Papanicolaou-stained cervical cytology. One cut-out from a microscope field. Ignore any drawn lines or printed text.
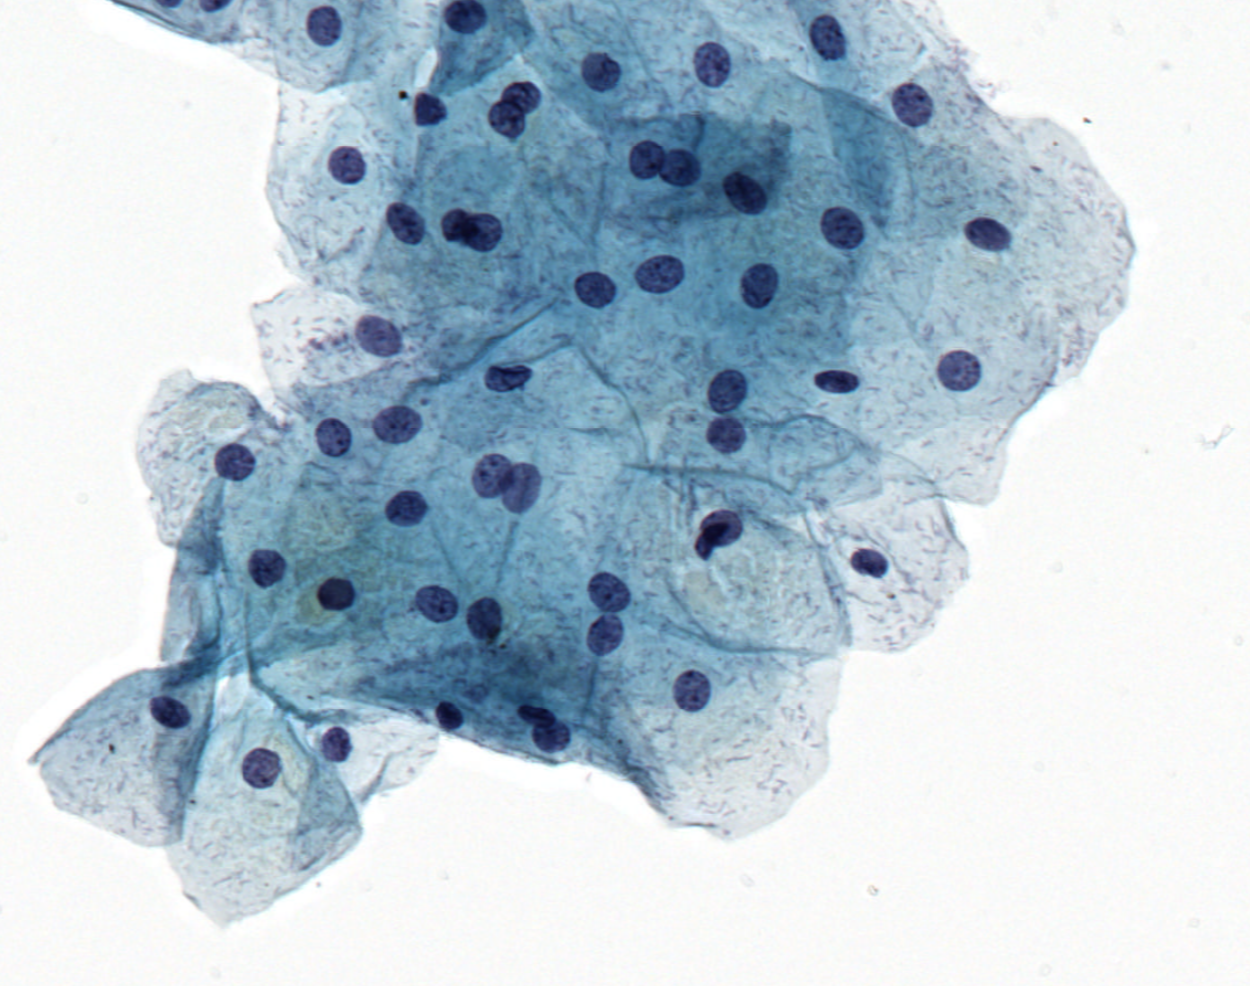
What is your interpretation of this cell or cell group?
Intermediate squamous cell(s).